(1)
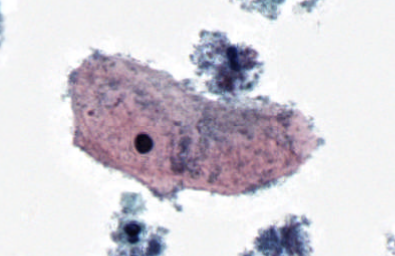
Cervical cytology, Papanicolaou stain.
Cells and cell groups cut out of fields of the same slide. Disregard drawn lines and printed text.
{"finding": "superficial squamous cell(s)", "category": "normal cellular component"}
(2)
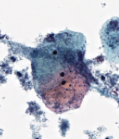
{"finding": "superficial squamous cell(s)", "category": "normal cellular component"}
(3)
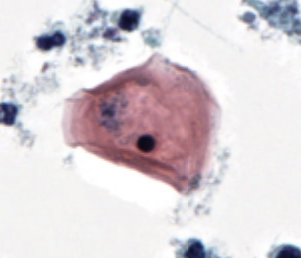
{"finding": "superficial squamous cell(s)", "category": "normal cellular component"}
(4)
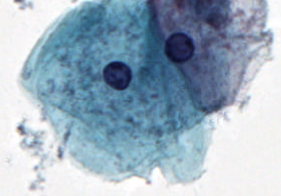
{"finding": "superficial squamous cell(s)", "category": "normal cellular component"}
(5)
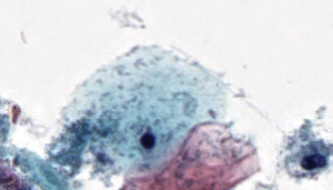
{"finding": "superficial squamous cell(s)", "category": "normal cellular component"}
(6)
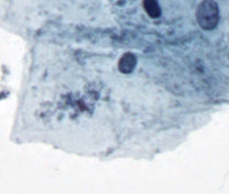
{"finding": "superficial squamous cell(s)", "category": "normal cellular component"}
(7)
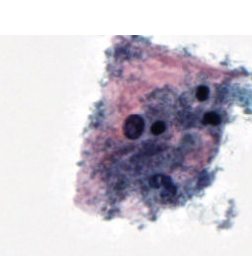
{"finding": "intermediate squamous cell(s)", "category": "normal cellular component"}